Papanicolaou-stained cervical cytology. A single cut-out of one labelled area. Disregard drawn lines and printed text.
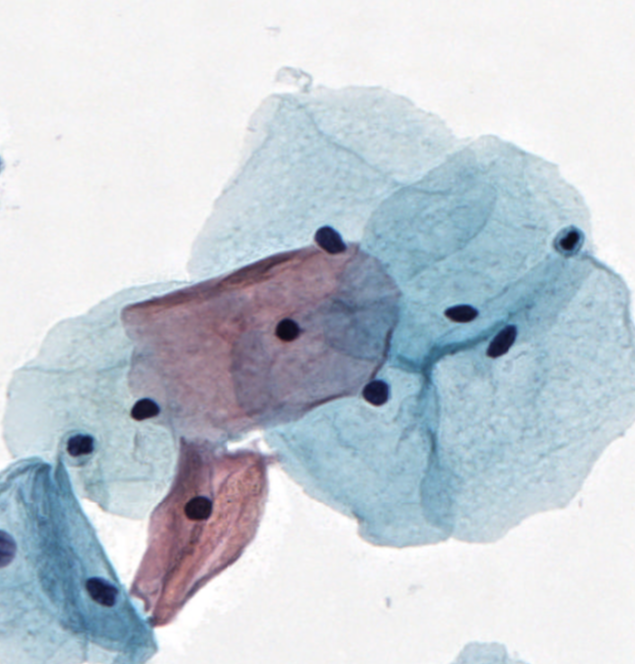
Superficial squamous cell(s). Category: normal cellular component.